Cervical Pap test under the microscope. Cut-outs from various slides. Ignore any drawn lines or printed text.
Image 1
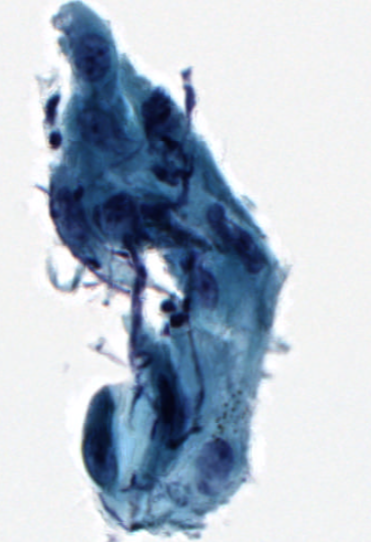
{"finding": "ASC-US", "category": "epithelial cell abnormality, squamous"}
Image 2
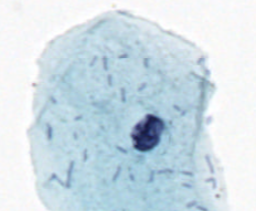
{"finding": "intermediate squamous cell(s)", "category": "normal cellular component"}
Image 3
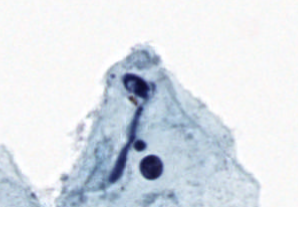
{"finding": "superficial squamous cell(s)", "category": "normal cellular component"}
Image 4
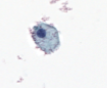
{"finding": "squamous metaplasia", "category": "non-neoplastic finding"}